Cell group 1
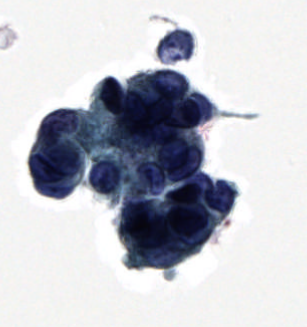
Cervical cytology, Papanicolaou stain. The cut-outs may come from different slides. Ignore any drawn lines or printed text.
{"finding": "HSIL", "category": "epithelial cell abnormality, squamous"}
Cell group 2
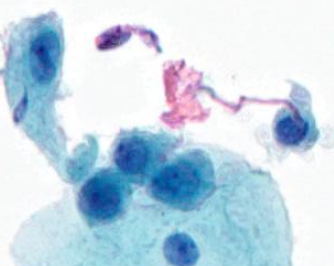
{"finding": "squamous metaplasia", "category": "non-neoplastic finding"}
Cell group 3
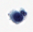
{"finding": "HSIL", "category": "epithelial cell abnormality, squamous"}
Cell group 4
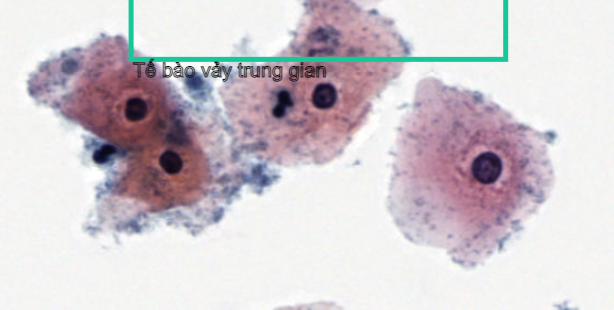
{"finding": "Gardnerella vaginalis", "category": "organism"}
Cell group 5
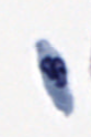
{"finding": "neutrophil(s)"}